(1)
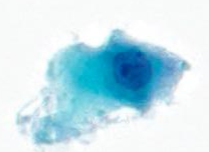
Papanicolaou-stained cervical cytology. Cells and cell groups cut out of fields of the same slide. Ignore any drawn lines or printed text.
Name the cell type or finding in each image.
The finding here is squamous metaplasia.
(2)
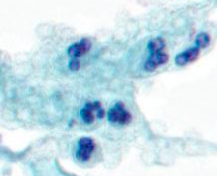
The finding here is neutrophil(s).
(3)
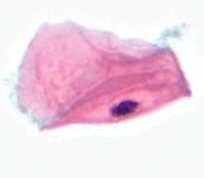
Superficial squamous cell(s).
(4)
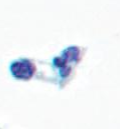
Read as neutrophil(s).
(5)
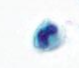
Neutrophil(s).
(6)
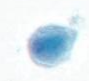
Seen here: Trichomonas vaginalis (category: organism).